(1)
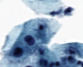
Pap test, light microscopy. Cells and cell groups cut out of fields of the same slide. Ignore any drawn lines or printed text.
Seen here: intermediate squamous cell(s) (category: normal cellular component).
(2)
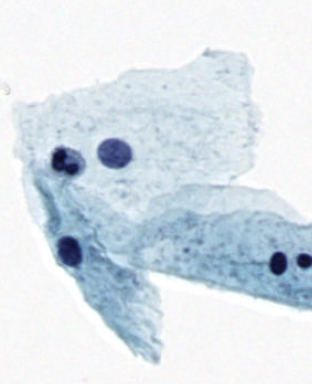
Interpretation: intermediate squamous cell(s).
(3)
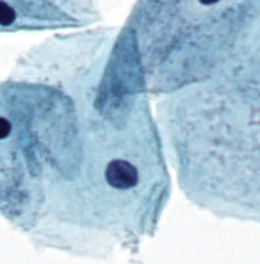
Read as intermediate squamous cell(s).
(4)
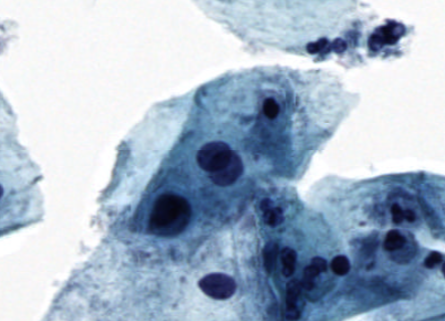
This shows intermediate squamous cell(s).
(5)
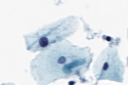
This shows intermediate squamous cell(s).
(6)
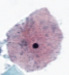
Gardnerella vaginalis (shift in flora suggestive of bacterial vaginosis). Category: organism.
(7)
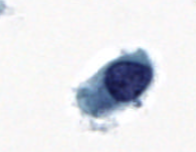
Read as squamous metaplasia.
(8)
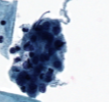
Interpretation: ASC-H.